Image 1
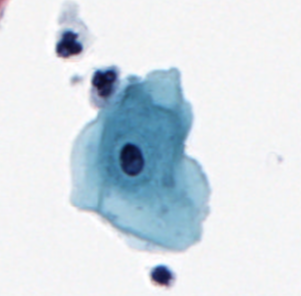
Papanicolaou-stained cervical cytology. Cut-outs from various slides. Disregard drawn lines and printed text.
Superficial squamous cell(s).
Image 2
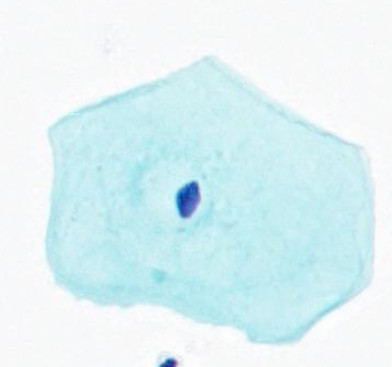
Read as superficial squamous cell(s).
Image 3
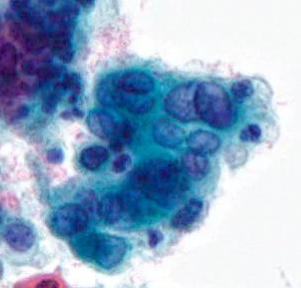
High-grade squamous intraepithelial lesion (HSIL). Category: epithelial cell abnormality, squamous.
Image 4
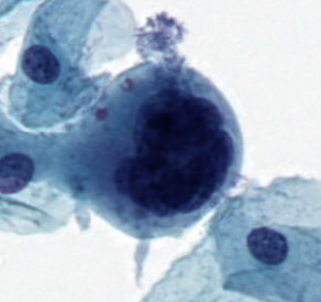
This shows high-grade squamous intraepithelial lesion (HSIL).